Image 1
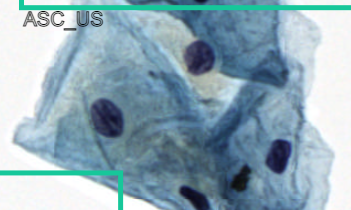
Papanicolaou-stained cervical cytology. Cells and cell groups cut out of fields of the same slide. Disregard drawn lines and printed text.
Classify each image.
Intermediate squamous cell(s).
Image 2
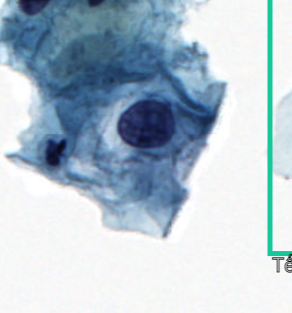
The finding here is LSIL.
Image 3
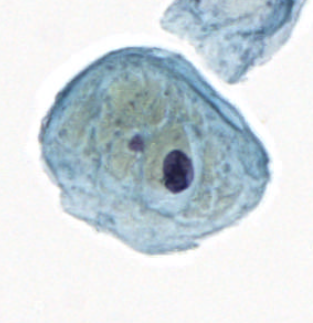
Interpretation: intermediate squamous cell(s).